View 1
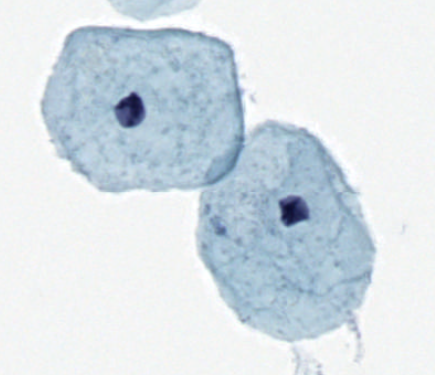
Gynecologic cytology (Pap test).
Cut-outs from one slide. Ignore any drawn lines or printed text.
Seen here: intermediate squamous cell(s) (category: normal cellular component).
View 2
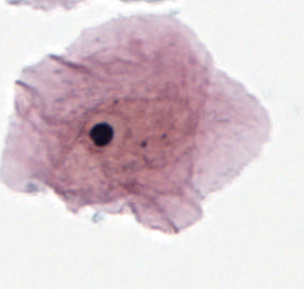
The finding here is superficial squamous cell(s).
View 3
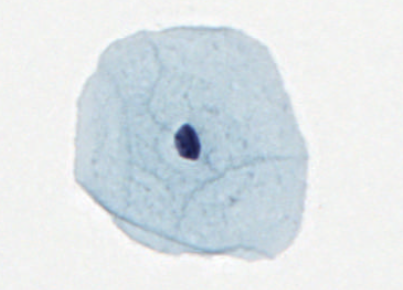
Read as intermediate squamous cell(s).
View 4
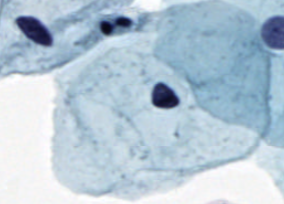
Intermediate squamous cell(s). Category: normal cellular component.